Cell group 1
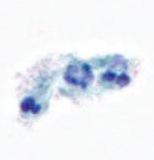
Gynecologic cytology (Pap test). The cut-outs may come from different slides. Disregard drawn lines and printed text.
Finding: neutrophil(s)
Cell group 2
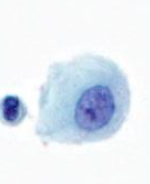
Finding: atypical squamous cells of undetermined significance (ASC-US)
Category: epithelial cell abnormality, squamous
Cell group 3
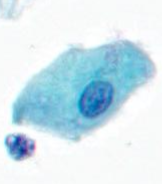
Finding: intermediate squamous cell(s)
Category: normal cellular component
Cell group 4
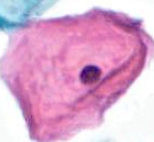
Finding: superficial squamous cell(s)
Category: normal cellular component